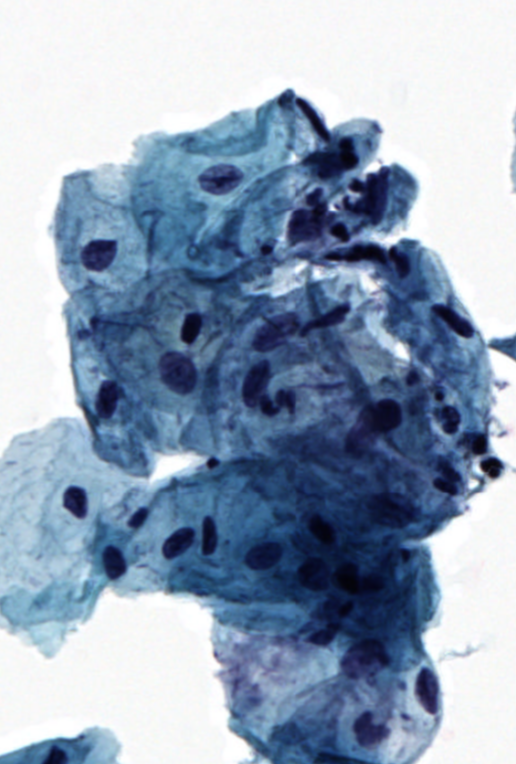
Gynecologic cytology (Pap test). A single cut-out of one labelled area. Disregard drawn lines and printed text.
Intermediate squamous cell(s).